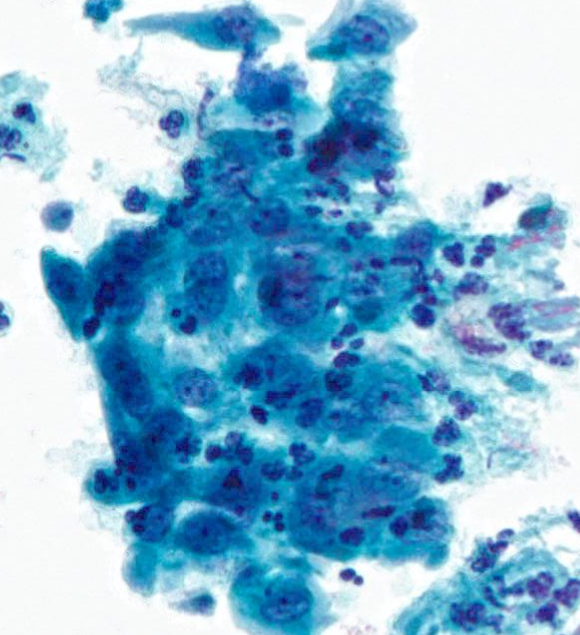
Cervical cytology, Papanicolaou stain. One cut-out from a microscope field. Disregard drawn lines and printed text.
Trichomonas vaginalis.